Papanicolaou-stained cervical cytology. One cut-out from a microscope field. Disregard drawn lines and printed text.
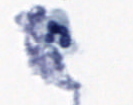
The finding here is neutrophil(s).